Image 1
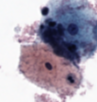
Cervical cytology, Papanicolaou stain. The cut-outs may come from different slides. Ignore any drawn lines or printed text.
Finding: Gardnerella vaginalis (shift in flora suggestive of bacterial vaginosis)
Category: organism
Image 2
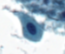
Finding: squamous metaplasia
Category: non-neoplastic finding